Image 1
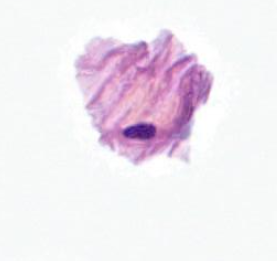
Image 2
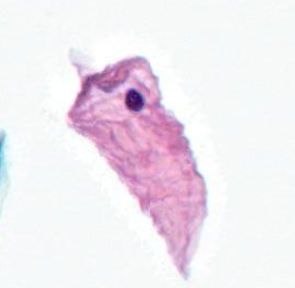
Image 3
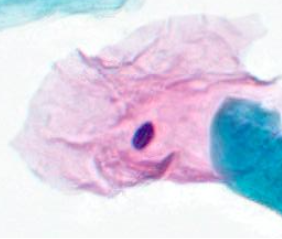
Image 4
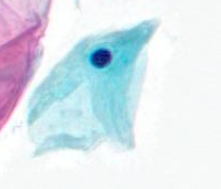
Pap test, light microscopy.
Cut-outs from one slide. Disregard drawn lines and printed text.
{"image_1": "superficial squamous cell(s)", "image_2": "superficial squamous cell(s)", "image_3": "superficial squamous cell(s)", "image_4": "superficial squamous cell(s)"}